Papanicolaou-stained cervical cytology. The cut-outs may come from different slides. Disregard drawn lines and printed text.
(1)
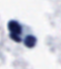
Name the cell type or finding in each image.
Interpretation: polymorphonuclear neutrophil(s).
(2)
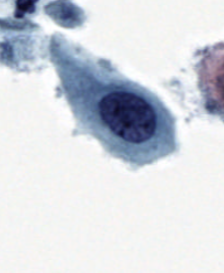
Read as squamous metaplasia.
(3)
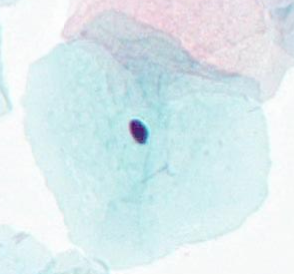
The finding here is superficial squamous cell(s).
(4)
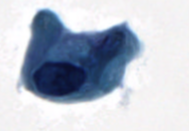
Interpretation: ASC-US.
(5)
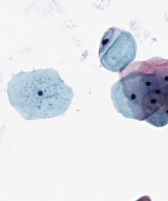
This shows superficial squamous cell(s).